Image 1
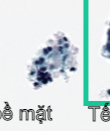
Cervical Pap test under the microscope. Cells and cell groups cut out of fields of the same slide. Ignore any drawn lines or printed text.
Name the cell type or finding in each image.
This shows polymorphonuclear neutrophil(s).
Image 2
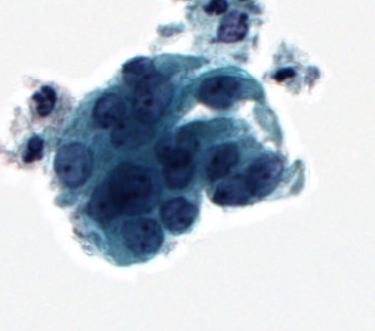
Read as endocervical cell(s).
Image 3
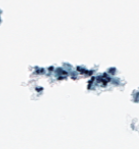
This shows polymorphonuclear neutrophil(s).
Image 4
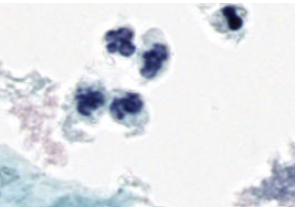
Interpretation: polymorphonuclear neutrophil(s).